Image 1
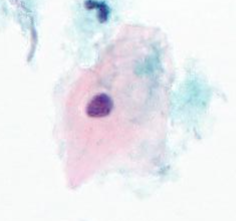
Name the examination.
Papanicolaou-stained cervical cytology.
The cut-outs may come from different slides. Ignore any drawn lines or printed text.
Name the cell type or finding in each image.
Interpretation: superficial squamous cell(s).
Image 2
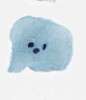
The finding here is intermediate squamous cell(s).